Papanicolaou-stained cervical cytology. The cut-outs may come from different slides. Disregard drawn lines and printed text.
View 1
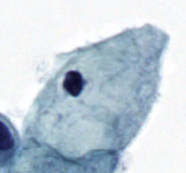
Finding: superficial squamous cell(s)
Category: normal cellular component
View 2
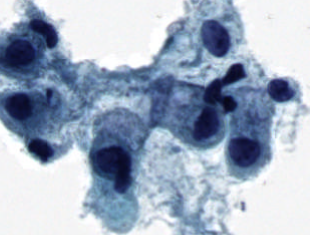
Finding: endocervical glandular cell(s)
Category: normal cellular component
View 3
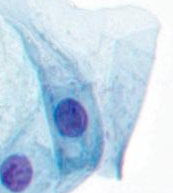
Finding: intermediate squamous cell(s)
Category: normal cellular component
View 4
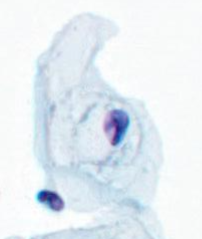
Finding: intermediate squamous cell(s)
Category: normal cellular component
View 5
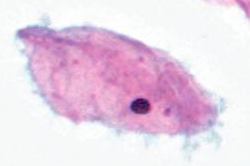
Finding: superficial squamous cell(s)
Category: normal cellular component